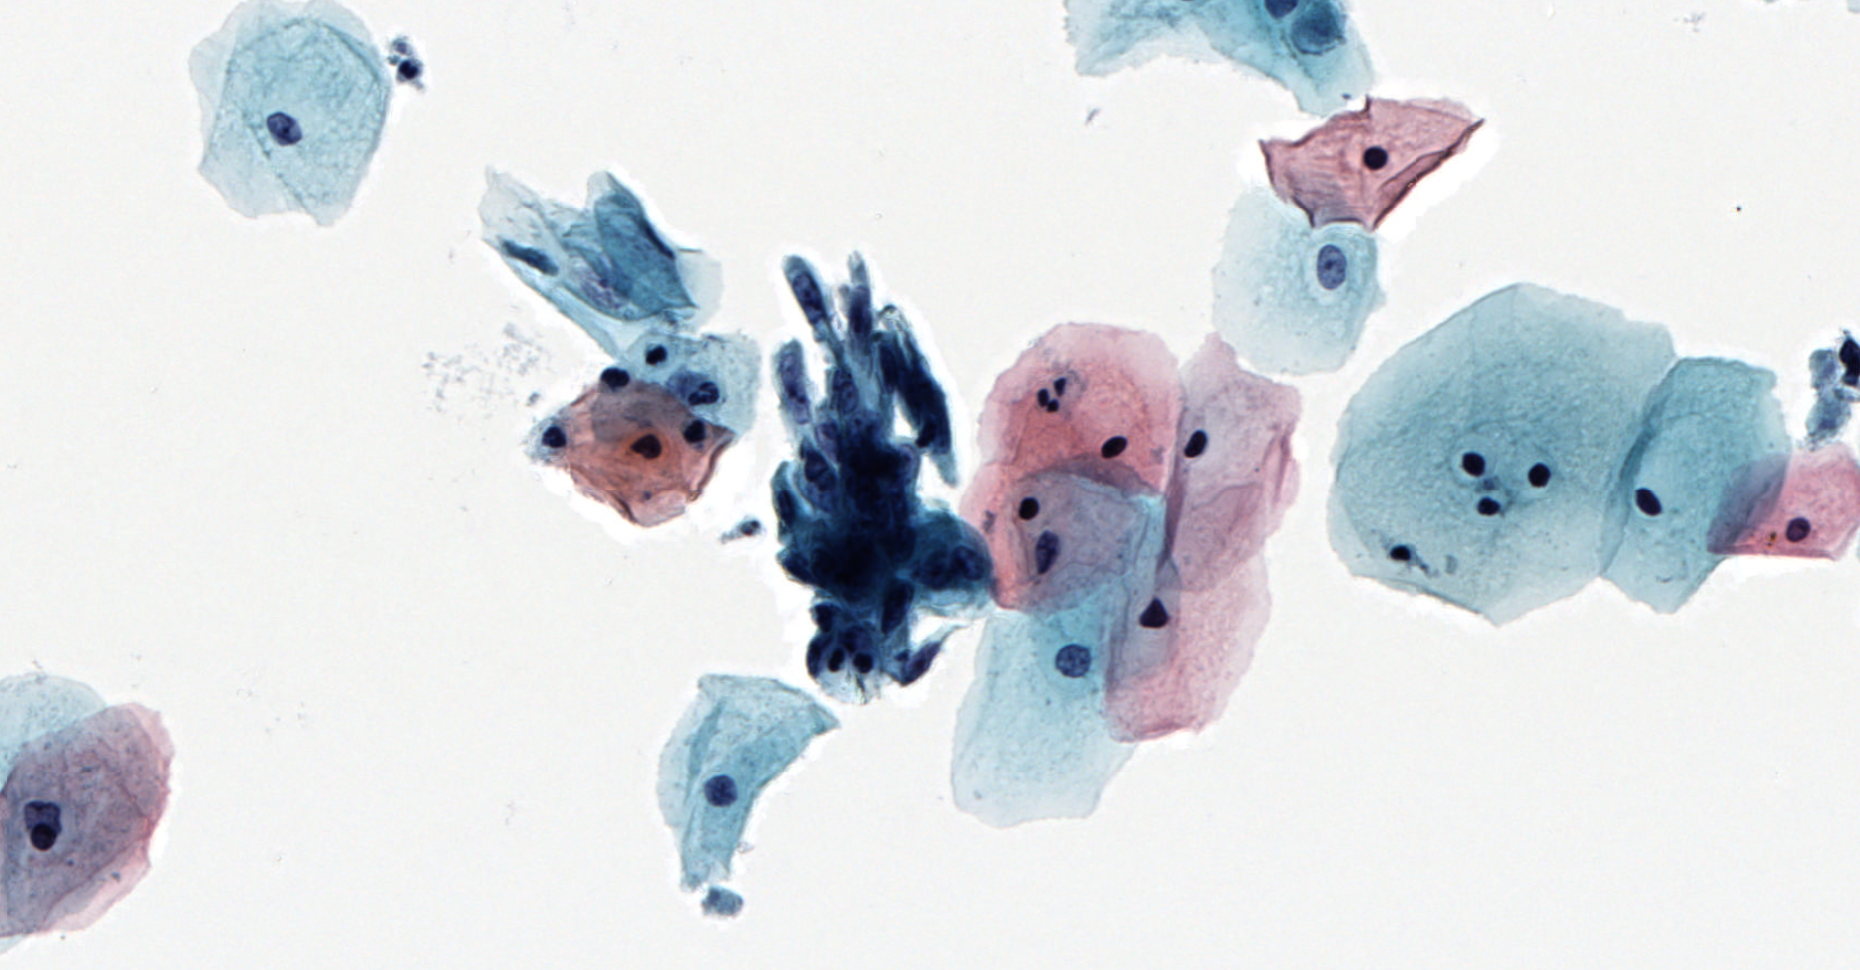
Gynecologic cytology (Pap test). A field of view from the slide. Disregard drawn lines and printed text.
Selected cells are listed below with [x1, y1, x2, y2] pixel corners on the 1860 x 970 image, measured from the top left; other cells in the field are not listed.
- [156, 2, 443, 267]: intermediate squamous cell(s)
- [520, 346, 713, 529]: superficial squamous cell(s)
- [1075, 486, 1301, 753]: superficial squamous cell(s)
- [1188, 169, 1450, 405]: intermediate squamous cell(s)
- [1511, 321, 1860, 672]: superficial squamous cell(s)